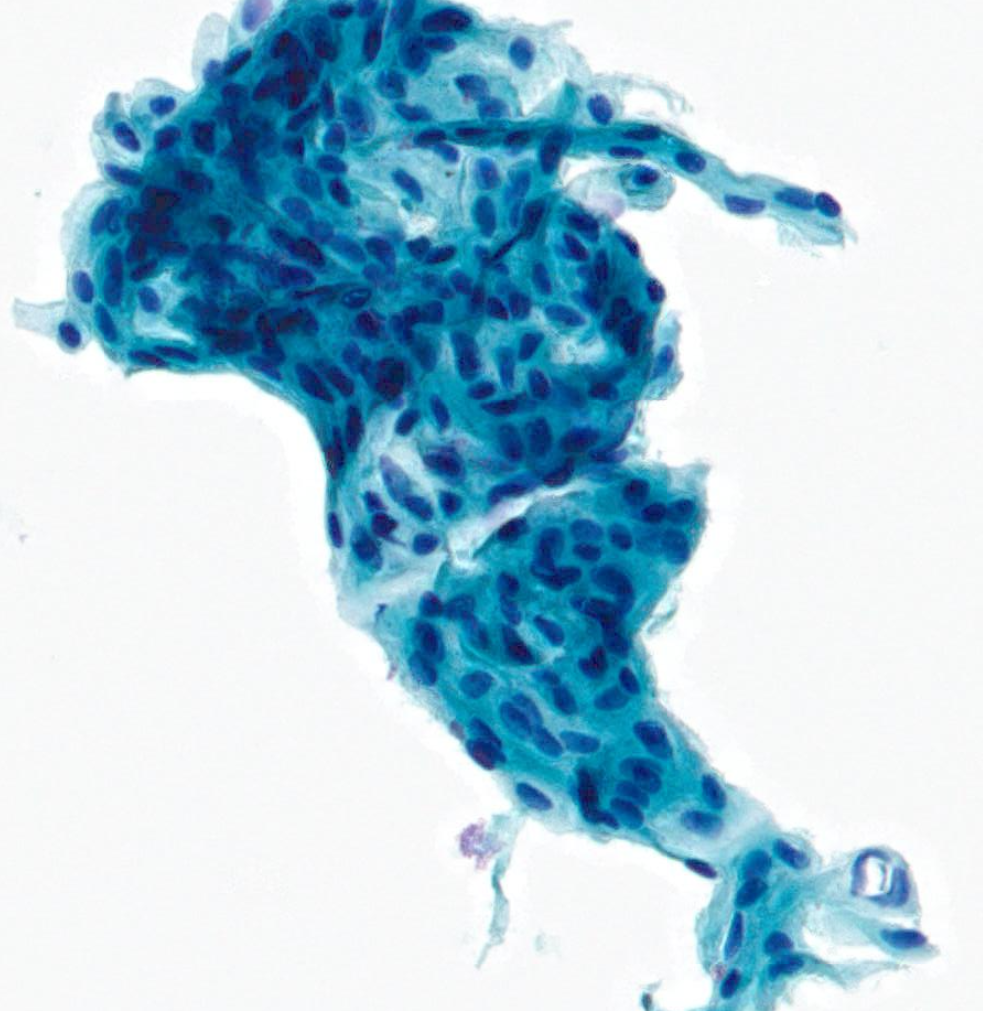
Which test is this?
Gynecologic cytology (Pap test).
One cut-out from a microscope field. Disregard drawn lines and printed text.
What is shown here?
Squamous metaplasia. Category: non-neoplastic finding.